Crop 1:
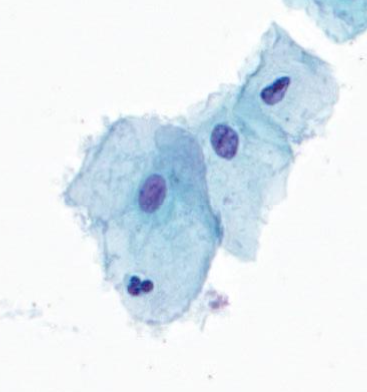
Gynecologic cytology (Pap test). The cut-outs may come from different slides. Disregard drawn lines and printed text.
{"finding": "intermediate squamous cell(s)", "category": "normal cellular component"}
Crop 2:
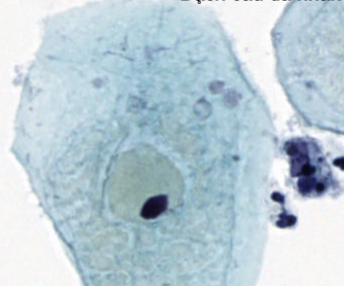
{"finding": "superficial squamous cell(s)", "category": "normal cellular component"}
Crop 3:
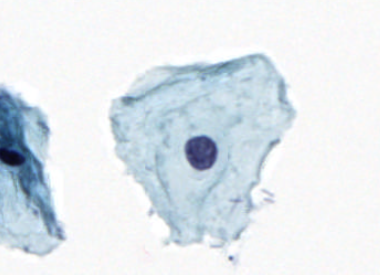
{"finding": "intermediate squamous cell(s)", "category": "normal cellular component"}
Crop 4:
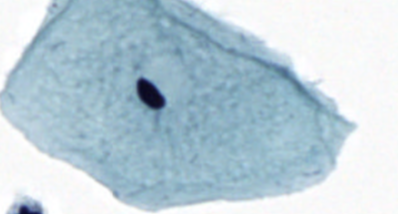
{"finding": "superficial squamous cell(s)", "category": "normal cellular component"}